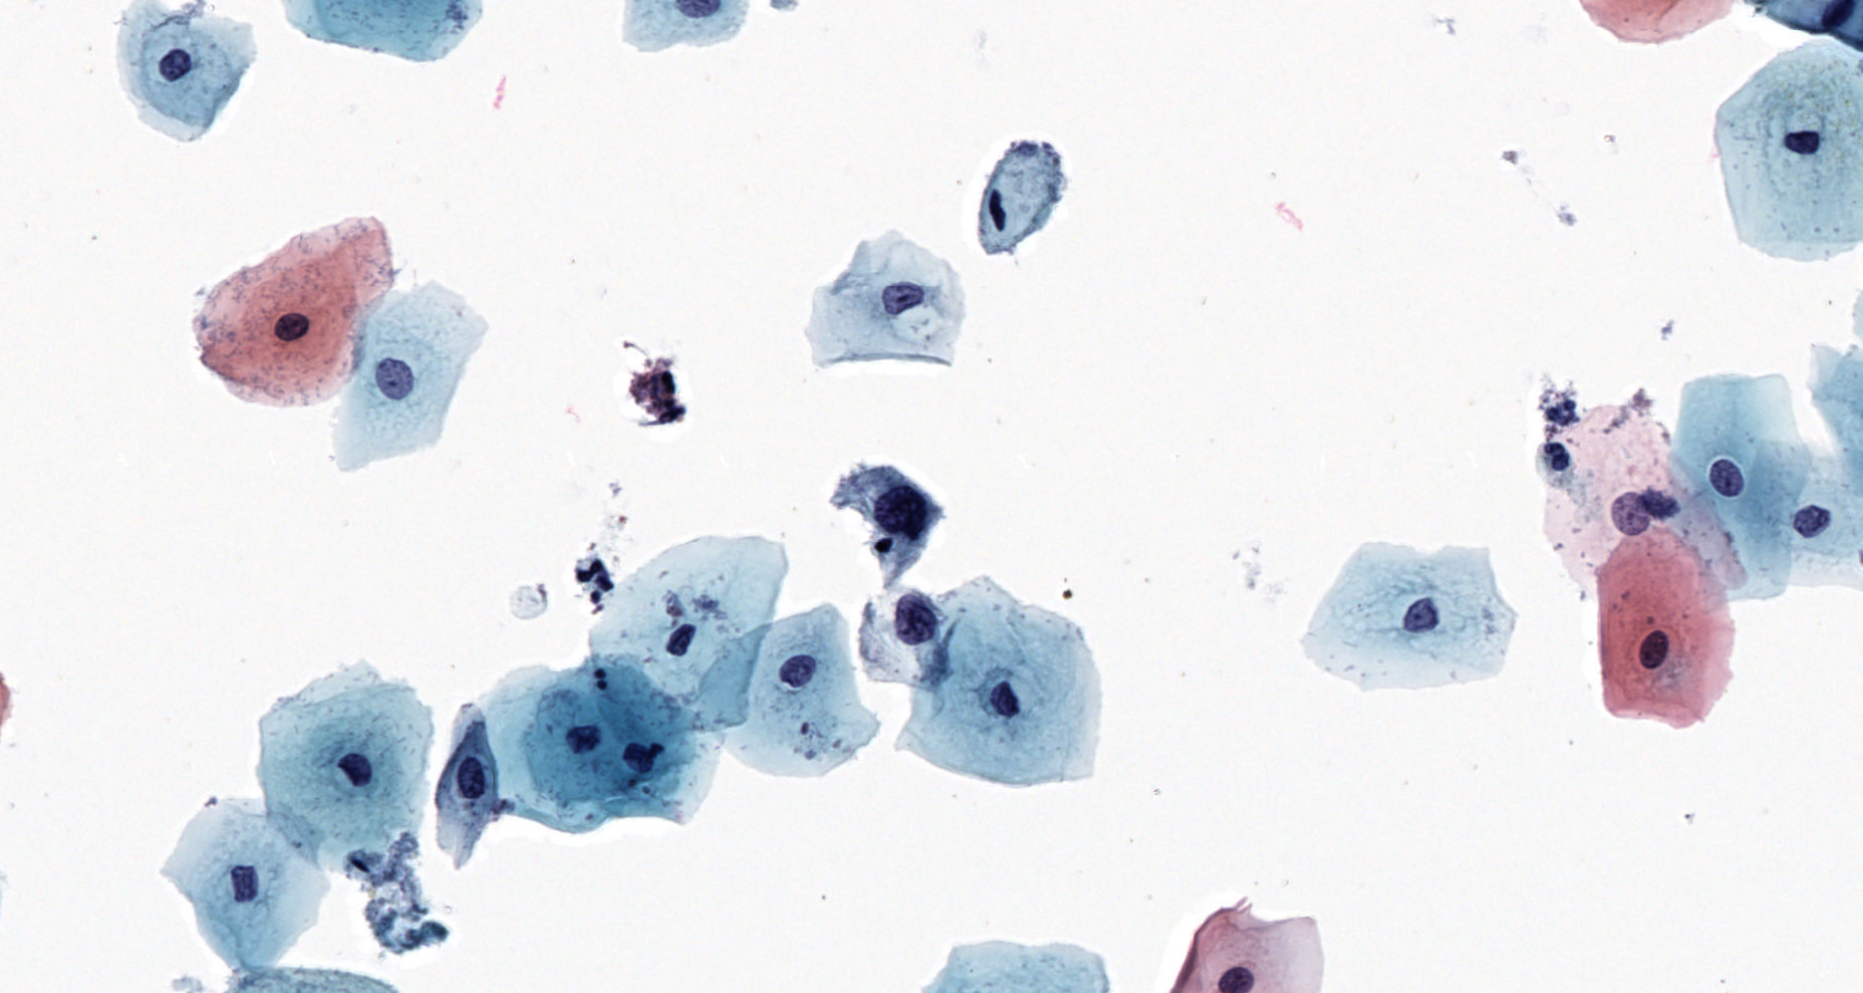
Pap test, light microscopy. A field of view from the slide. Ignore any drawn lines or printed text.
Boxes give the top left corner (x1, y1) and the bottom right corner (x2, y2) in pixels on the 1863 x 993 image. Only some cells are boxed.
1. Superficial squamous cell(s): x1=191, y1=184, x2=396, y2=437
2. High-grade squamous intraepithelial lesion (HSIL): x1=794, y1=443, x2=986, y2=604